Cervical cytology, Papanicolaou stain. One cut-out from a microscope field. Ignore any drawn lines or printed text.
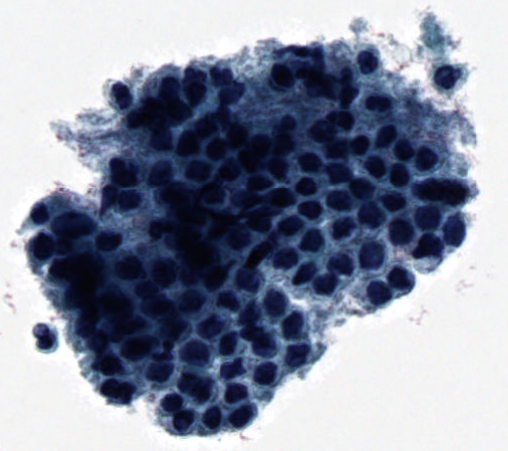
Endocervical glandular cell(s). Category: normal cellular component.